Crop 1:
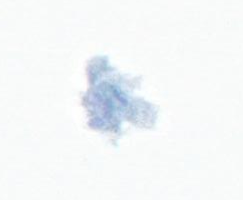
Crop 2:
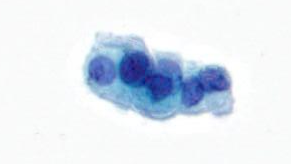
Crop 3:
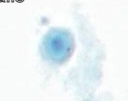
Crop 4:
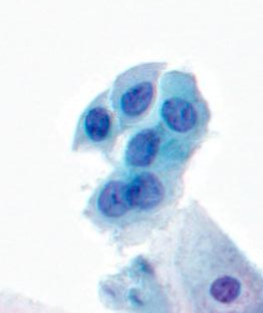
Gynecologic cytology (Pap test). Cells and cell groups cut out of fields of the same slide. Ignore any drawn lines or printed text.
Crop 1: Trichomonas vaginalis
Crop 2: endocervical glandular cell(s)
Crop 3: Trichomonas vaginalis
Crop 4: Trichomonas vaginalis